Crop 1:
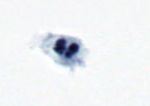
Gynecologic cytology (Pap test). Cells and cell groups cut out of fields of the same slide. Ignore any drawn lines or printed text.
Finding: polymorphonuclear neutrophil(s)
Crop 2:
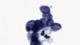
Finding: high-grade squamous intraepithelial lesion (HSIL)
Category: epithelial cell abnormality, squamous
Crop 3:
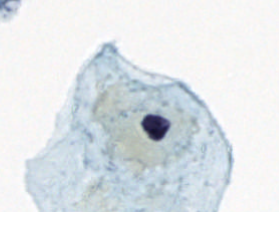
Finding: intermediate squamous cell(s)
Category: normal cellular component
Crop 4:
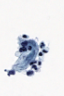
Finding: polymorphonuclear neutrophil(s)